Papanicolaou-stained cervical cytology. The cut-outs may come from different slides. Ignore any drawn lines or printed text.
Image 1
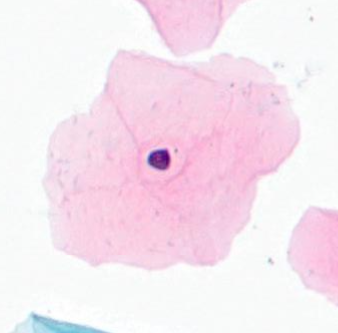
Finding: superficial squamous cell(s)
Category: normal cellular component
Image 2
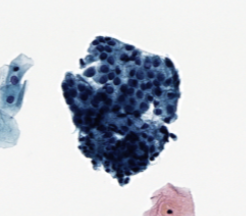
Finding: endometrial cells
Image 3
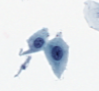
Finding: squamous metaplasia
Category: non-neoplastic finding
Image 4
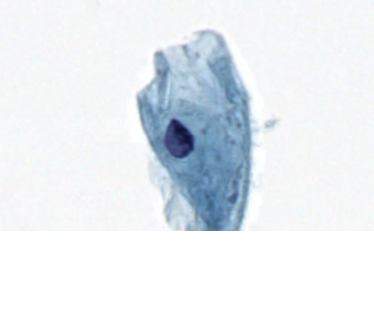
Finding: intermediate squamous cell(s)
Category: normal cellular component